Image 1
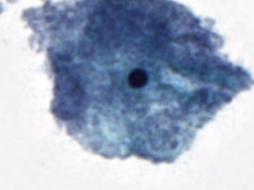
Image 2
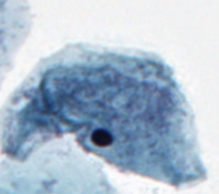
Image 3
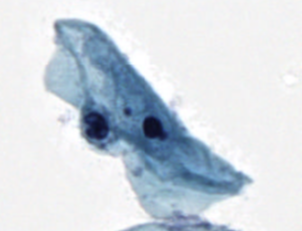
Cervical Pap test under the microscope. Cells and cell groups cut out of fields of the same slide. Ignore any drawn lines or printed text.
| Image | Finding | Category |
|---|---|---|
| 1 | Gardnerella vaginalis (shift in flora suggestive of bacterial vaginosis) | organism |
| 2 | superficial squamous cell(s) | normal cellular component |
| 3 | superficial squamous cell(s) | normal cellular component |